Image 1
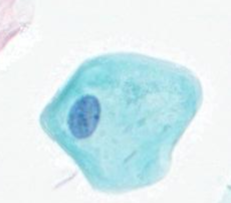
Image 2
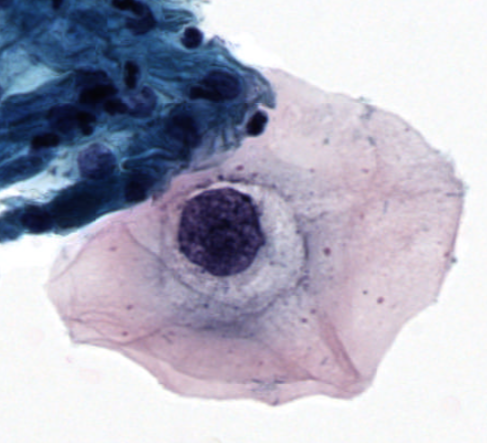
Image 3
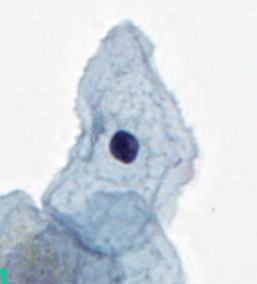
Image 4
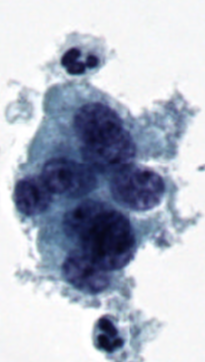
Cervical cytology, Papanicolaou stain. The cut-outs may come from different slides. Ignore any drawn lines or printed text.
Image 1: parabasal cell(s)
Image 2: low-grade squamous intraepithelial lesion (LSIL)
Image 3: intermediate squamous cell(s)
Image 4: endocervical glandular cell(s)